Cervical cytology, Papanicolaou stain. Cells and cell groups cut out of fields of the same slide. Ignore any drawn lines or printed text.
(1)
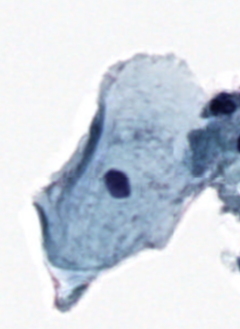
Read as superficial squamous cell(s).
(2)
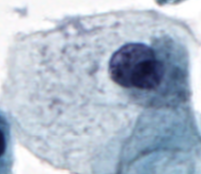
Read as atypical squamous cells of undetermined significance (ASC-US).
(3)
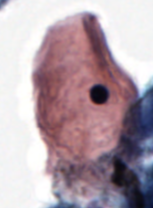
This shows superficial squamous cell(s).
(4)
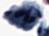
Endocervical glandular cell(s). Category: normal cellular component.
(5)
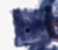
Gardnerella vaginalis. Category: organism.
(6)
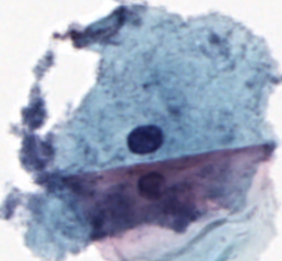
Read as intermediate squamous cell(s).
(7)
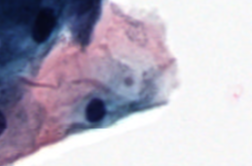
Seen here: superficial squamous cell(s) (category: normal cellular component).
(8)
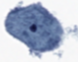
This shows Gardnerella vaginalis.